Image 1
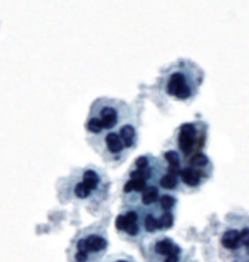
Papanicolaou-stained cervical cytology.
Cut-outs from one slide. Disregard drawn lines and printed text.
{"finding": "neutrophil(s)"}
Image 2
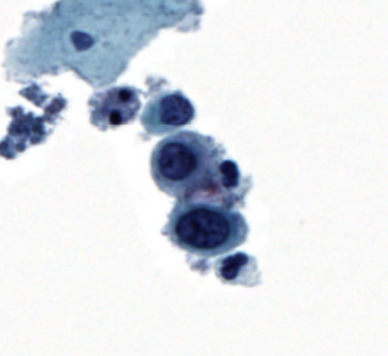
{"finding": "ASC-H", "category": "epithelial cell abnormality, squamous"}
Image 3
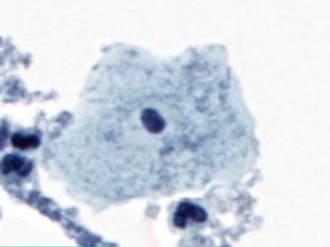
{"finding": "superficial squamous cell(s)", "category": "normal cellular component"}
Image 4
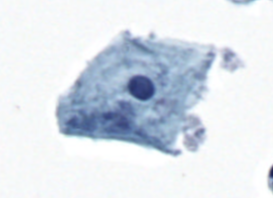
{"finding": "intermediate squamous cell(s)", "category": "normal cellular component"}
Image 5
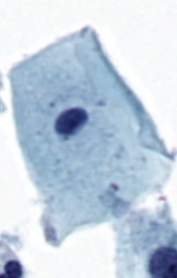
{"finding": "superficial squamous cell(s)", "category": "normal cellular component"}